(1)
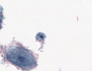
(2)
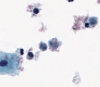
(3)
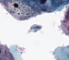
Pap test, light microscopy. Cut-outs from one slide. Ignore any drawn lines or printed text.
Image 1: Trichomonas vaginalis
Image 2: Trichomonas vaginalis
Image 3: Trichomonas vaginalis